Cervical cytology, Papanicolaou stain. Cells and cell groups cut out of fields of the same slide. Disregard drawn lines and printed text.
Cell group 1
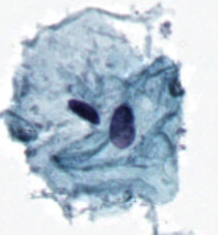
Finding: superficial squamous cell(s)
Category: normal cellular component
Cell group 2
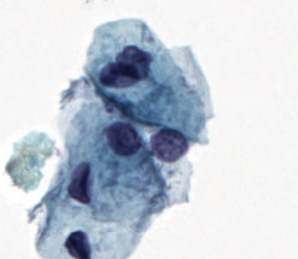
Finding: intermediate squamous cell(s)
Category: normal cellular component
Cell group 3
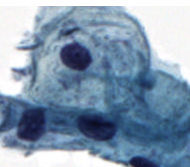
Finding: intermediate squamous cell(s)
Category: normal cellular component
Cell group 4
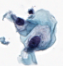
Finding: low-grade squamous intraepithelial lesion (LSIL)
Category: epithelial cell abnormality, squamous
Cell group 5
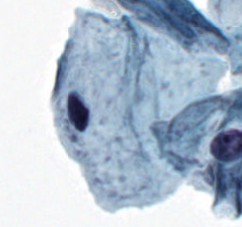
Finding: intermediate squamous cell(s)
Category: normal cellular component